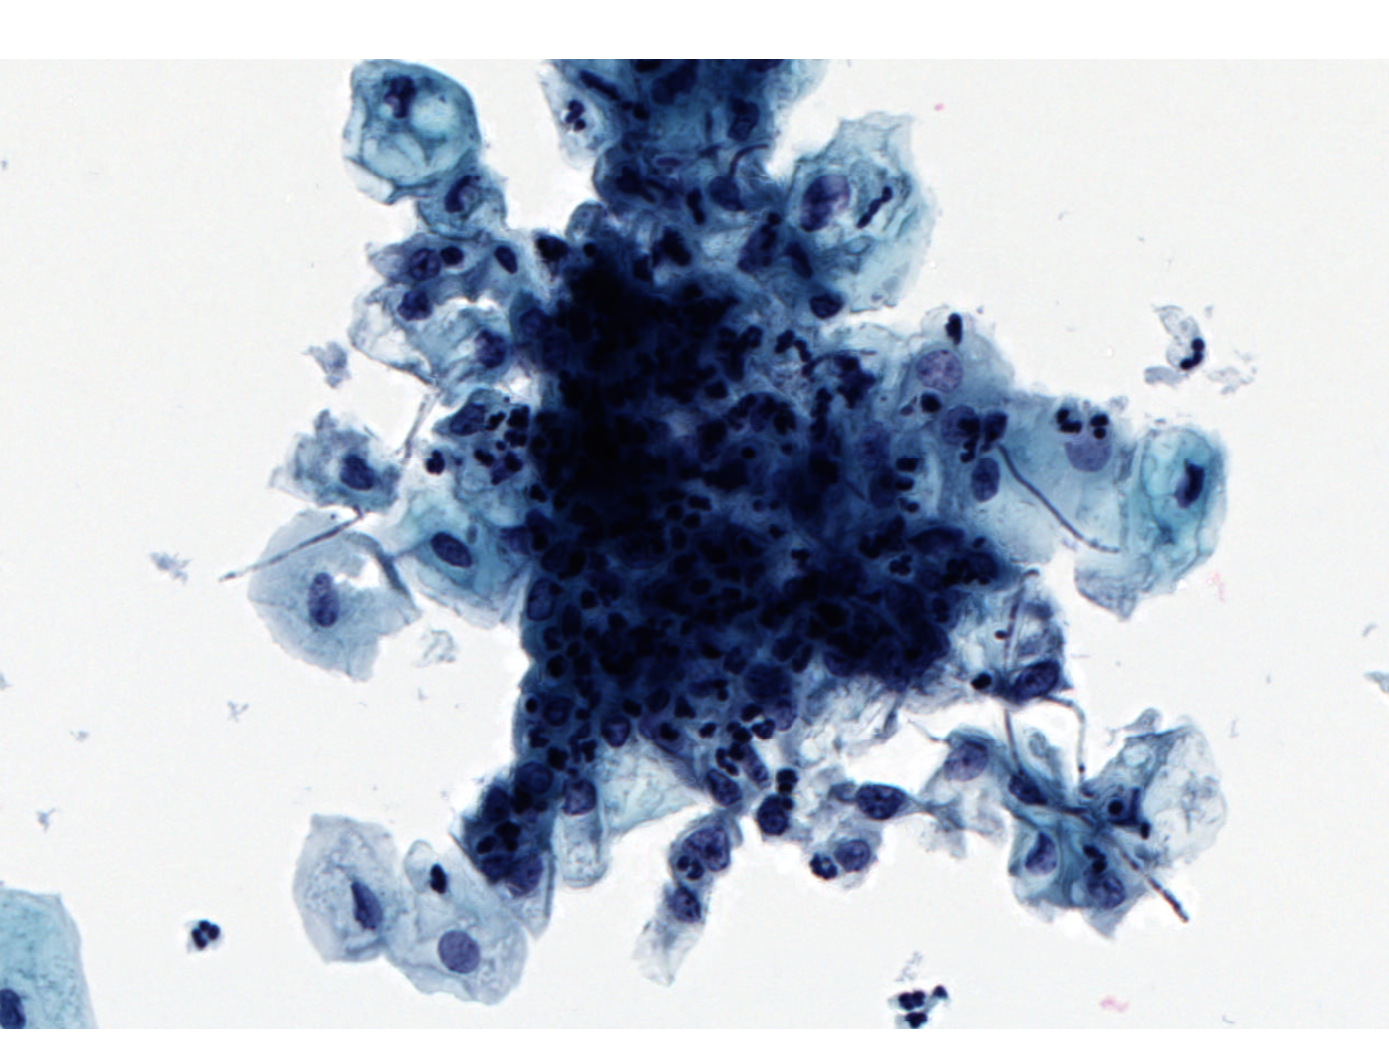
Gynecologic cytology (Pap test).
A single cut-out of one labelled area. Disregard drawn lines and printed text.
Seen here: fungal organisms morphologically consistent with Candida spp. (category: organism).